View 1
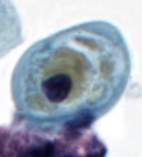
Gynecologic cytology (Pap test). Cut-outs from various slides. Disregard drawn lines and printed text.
Finding: parabasal cell(s)
Category: normal cellular component
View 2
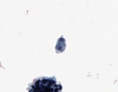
Finding: Trichomonas vaginalis
Category: organism